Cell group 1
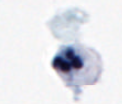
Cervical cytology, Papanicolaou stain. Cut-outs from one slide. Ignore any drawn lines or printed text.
{"finding": "neutrophil(s)"}
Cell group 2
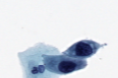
{"finding": "ASC-H", "category": "epithelial cell abnormality, squamous"}